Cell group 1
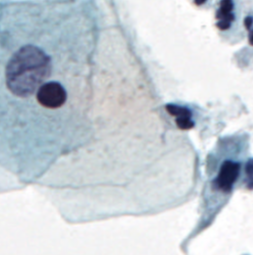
Pap test, light microscopy.
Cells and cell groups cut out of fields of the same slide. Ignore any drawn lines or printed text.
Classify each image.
The finding here is superficial squamous cell(s).
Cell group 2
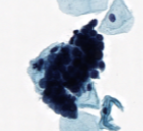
Endocervical cell(s).
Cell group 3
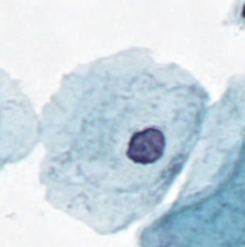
Interpretation: intermediate squamous cell(s).
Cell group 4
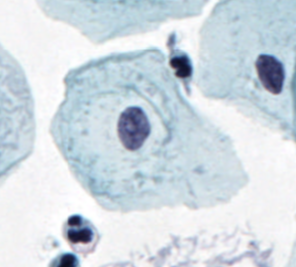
Intermediate squamous cell(s).